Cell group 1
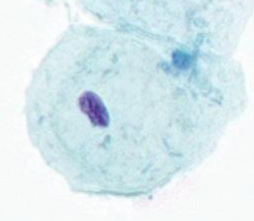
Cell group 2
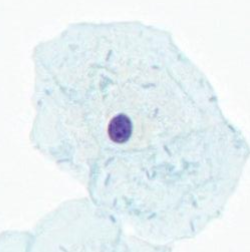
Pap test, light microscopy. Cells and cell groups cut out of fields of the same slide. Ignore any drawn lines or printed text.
Cell group 1: intermediate squamous cell(s)
Cell group 2: intermediate squamous cell(s)